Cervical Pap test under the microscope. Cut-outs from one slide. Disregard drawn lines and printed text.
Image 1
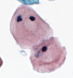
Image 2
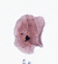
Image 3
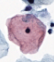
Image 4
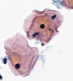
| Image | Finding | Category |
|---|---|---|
| 1 | superficial squamous cell(s) | normal cellular component |
| 2 | superficial squamous cell(s) | normal cellular component |
| 3 | superficial squamous cell(s) | normal cellular component |
| 4 | superficial squamous cell(s) | normal cellular component |